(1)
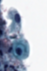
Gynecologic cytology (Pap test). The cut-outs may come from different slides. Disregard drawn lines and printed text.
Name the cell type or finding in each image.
Seen here: parabasal cell(s) (category: normal cellular component).
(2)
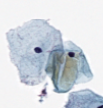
The finding here is intermediate squamous cell(s).
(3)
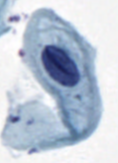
Seen here: atypical squamous cells of undetermined significance (ASC-US) (category: epithelial cell abnormality, squamous).
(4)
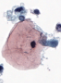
The finding here is superficial squamous cell(s).
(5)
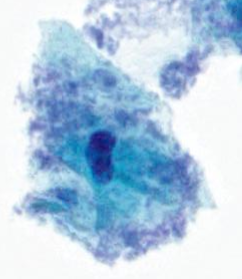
The finding here is Gardnerella vaginalis.